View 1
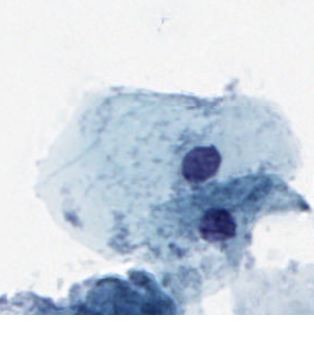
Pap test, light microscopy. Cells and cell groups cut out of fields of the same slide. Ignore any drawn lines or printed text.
Read as intermediate squamous cell(s).
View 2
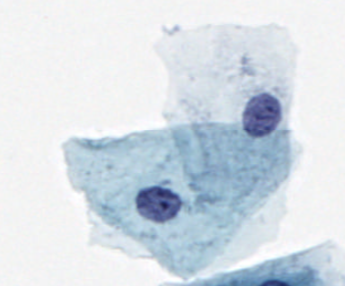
The finding here is intermediate squamous cell(s).
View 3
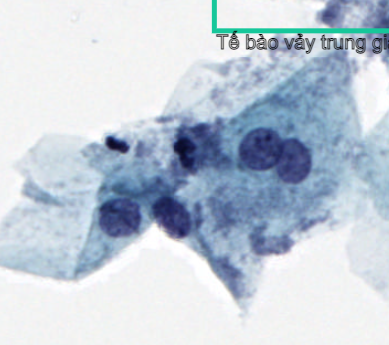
Interpretation: intermediate squamous cell(s).
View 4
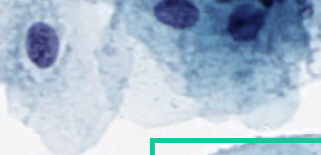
The finding here is intermediate squamous cell(s).
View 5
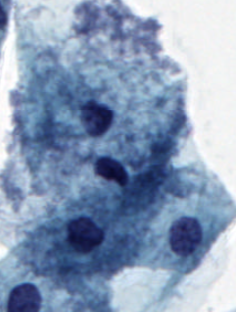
This shows Gardnerella vaginalis (shift in flora suggestive of bacterial vaginosis).